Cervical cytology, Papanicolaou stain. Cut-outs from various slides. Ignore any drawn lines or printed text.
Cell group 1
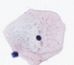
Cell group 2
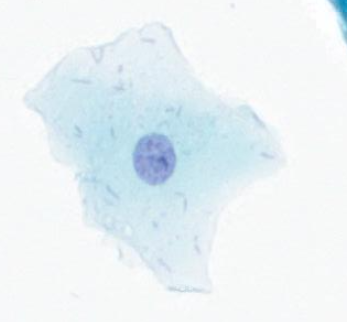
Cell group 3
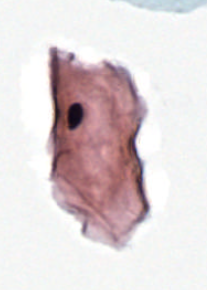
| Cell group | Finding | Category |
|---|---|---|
| 1 | superficial squamous cell(s) | normal cellular component |
| 2 | intermediate squamous cell(s) | normal cellular component |
| 3 | superficial squamous cell(s) | normal cellular component |